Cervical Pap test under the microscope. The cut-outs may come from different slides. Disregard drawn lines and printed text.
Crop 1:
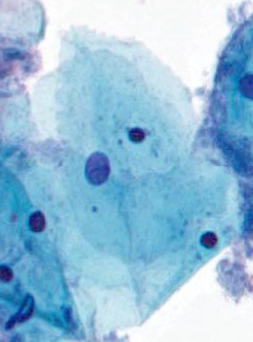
Seen here: intermediate squamous cell(s) (category: normal cellular component).
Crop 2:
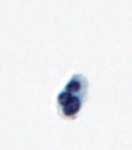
Polymorphonuclear neutrophil(s).
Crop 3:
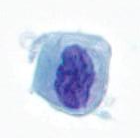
This shows high-grade squamous intraepithelial lesion (HSIL).
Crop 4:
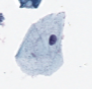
Interpretation: intermediate squamous cell(s).